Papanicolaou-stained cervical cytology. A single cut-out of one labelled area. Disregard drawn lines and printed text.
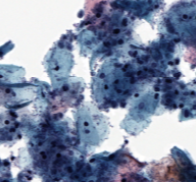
Finding: Gardnerella vaginalis (shift in flora suggestive of bacterial vaginosis)
Category: organism